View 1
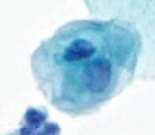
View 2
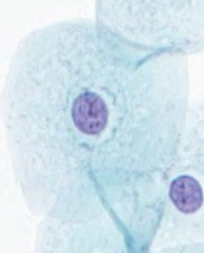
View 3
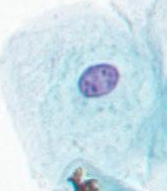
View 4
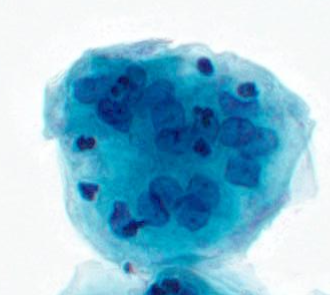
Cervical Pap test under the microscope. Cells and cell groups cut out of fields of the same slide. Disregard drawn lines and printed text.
View 1: squamous metaplasia
View 2: intermediate squamous cell(s)
View 3: intermediate squamous cell(s)
View 4: squamous metaplasia